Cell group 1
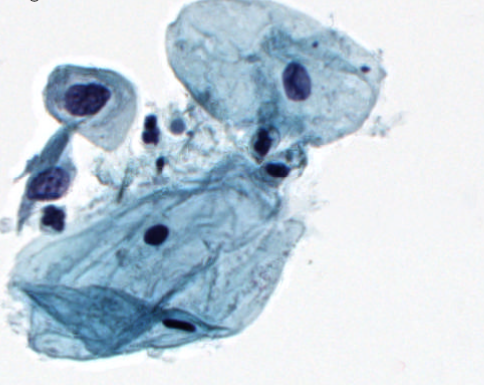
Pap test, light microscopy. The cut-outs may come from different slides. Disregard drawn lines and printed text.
Seen here: intermediate squamous cell(s) (category: normal cellular component).
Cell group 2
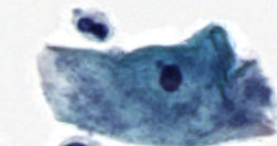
Intermediate squamous cell(s). Category: normal cellular component.
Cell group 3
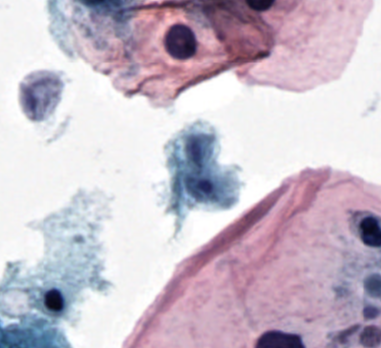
Trichomonas vaginalis. Category: organism.
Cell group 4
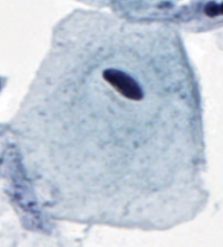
The finding here is superficial squamous cell(s).
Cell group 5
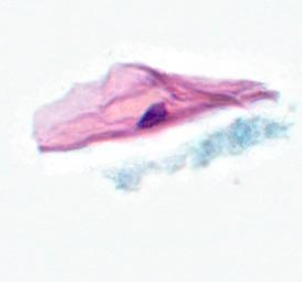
Read as superficial squamous cell(s).
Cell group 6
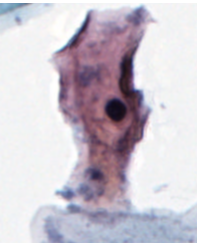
This shows superficial squamous cell(s).